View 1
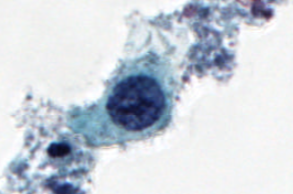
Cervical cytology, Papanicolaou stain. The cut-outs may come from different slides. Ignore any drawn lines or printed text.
Finding: HSIL
Category: epithelial cell abnormality, squamous
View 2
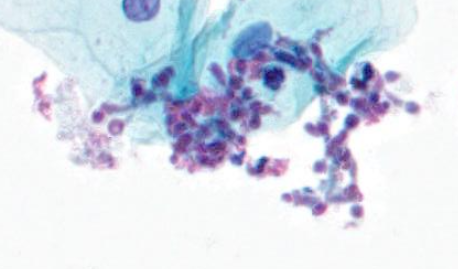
Finding: Candida spp.
Category: organism
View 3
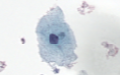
Finding: intermediate squamous cell(s)
Category: normal cellular component
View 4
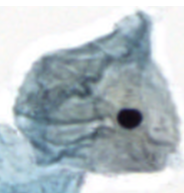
Finding: superficial squamous cell(s)
Category: normal cellular component
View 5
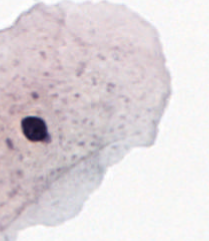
Finding: superficial squamous cell(s)
Category: normal cellular component
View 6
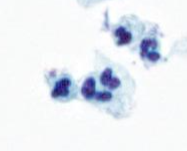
Finding: polymorphonuclear neutrophil(s)
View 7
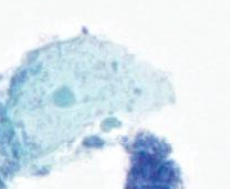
Finding: superficial squamous cell(s)
Category: normal cellular component
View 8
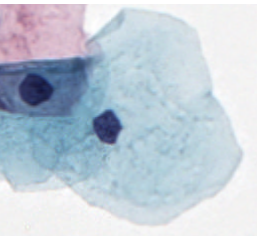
Finding: intermediate squamous cell(s)
Category: normal cellular component